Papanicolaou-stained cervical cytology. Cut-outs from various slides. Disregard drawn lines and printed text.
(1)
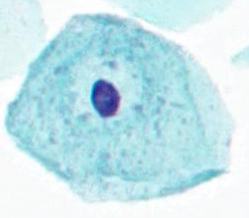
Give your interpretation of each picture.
Intermediate squamous cell(s).
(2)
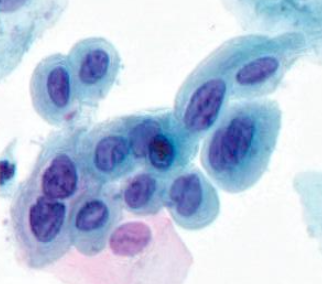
ASC-H. Category: epithelial cell abnormality, squamous.